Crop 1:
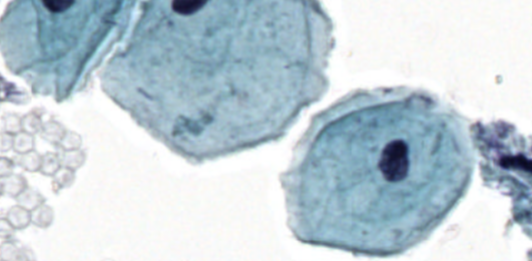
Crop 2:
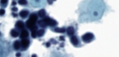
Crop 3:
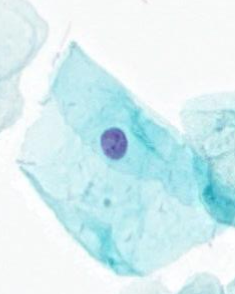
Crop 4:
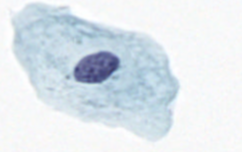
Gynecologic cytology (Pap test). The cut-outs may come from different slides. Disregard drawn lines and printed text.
Crop 1: intermediate squamous cell(s)
Crop 2: HSIL
Crop 3: intermediate squamous cell(s)
Crop 4: intermediate squamous cell(s)